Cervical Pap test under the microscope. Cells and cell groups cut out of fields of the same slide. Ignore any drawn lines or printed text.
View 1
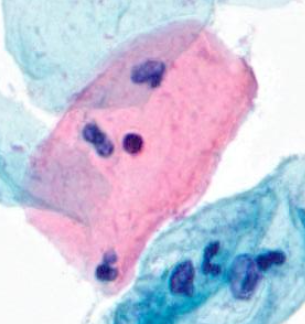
Interpretation: superficial squamous cell(s).
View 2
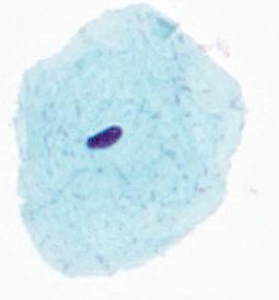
The finding here is superficial squamous cell(s).
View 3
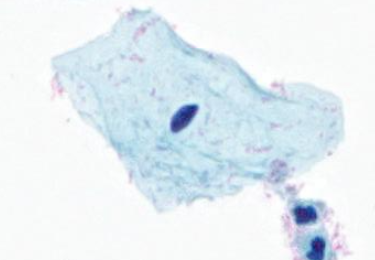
Seen here: superficial squamous cell(s) (category: normal cellular component).